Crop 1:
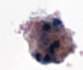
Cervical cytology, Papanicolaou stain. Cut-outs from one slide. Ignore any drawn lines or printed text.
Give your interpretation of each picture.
The finding here is Gardnerella vaginalis.
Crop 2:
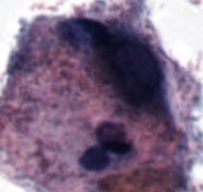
Read as Gardnerella vaginalis.
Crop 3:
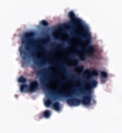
Gardnerella vaginalis.